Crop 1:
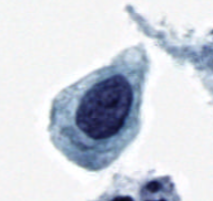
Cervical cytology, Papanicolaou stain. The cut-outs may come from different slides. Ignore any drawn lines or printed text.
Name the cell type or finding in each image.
Seen here: ASC-H (category: epithelial cell abnormality, squamous).
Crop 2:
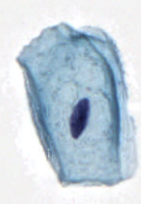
Seen here: intermediate squamous cell(s) (category: normal cellular component).
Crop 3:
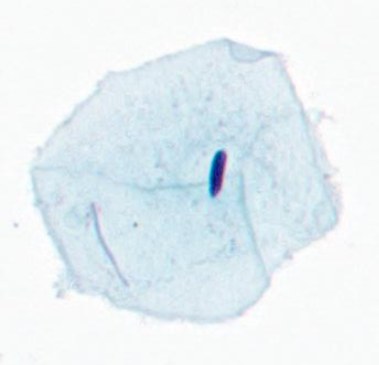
Read as superficial squamous cell(s).
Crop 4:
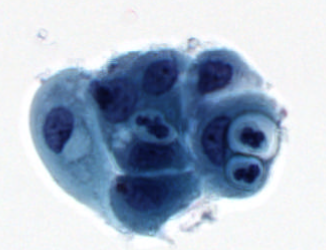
This shows high-grade squamous intraepithelial lesion (HSIL).
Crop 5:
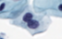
This shows atypical squamous cells of undetermined significance (ASC-US).